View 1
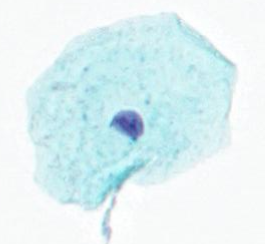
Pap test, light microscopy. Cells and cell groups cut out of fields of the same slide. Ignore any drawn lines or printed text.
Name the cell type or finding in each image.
Intermediate squamous cell(s). Category: normal cellular component.
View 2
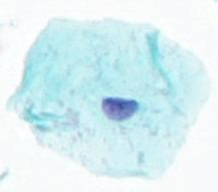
This shows intermediate squamous cell(s).
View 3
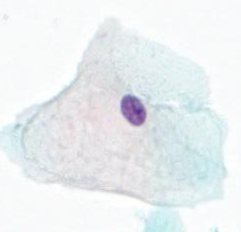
Read as superficial squamous cell(s).
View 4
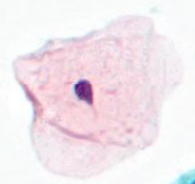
Read as superficial squamous cell(s).
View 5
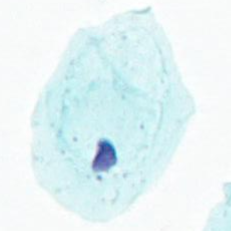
Superficial squamous cell(s). Category: normal cellular component.
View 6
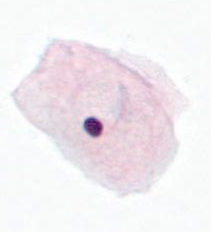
Interpretation: superficial squamous cell(s).
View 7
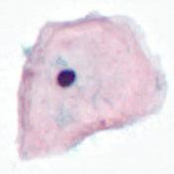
The finding here is superficial squamous cell(s).
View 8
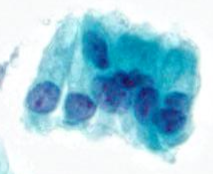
This shows endocervical glandular cell(s).